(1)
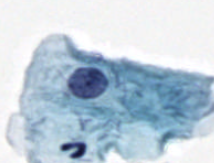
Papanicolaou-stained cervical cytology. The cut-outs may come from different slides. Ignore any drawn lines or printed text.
This shows intermediate squamous cell(s).
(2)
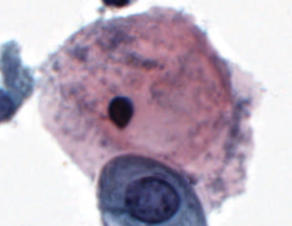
Seen here: superficial squamous cell(s) (category: normal cellular component).
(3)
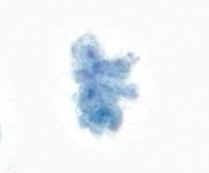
Seen here: Trichomonas vaginalis (category: organism).